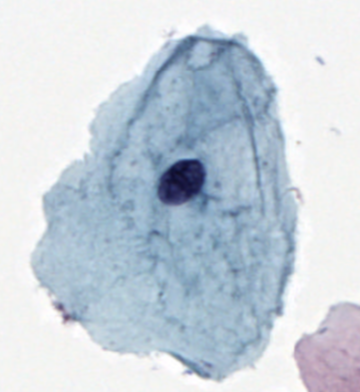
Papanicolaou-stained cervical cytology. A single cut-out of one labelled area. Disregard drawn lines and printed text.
Intermediate squamous cell(s). Category: normal cellular component.